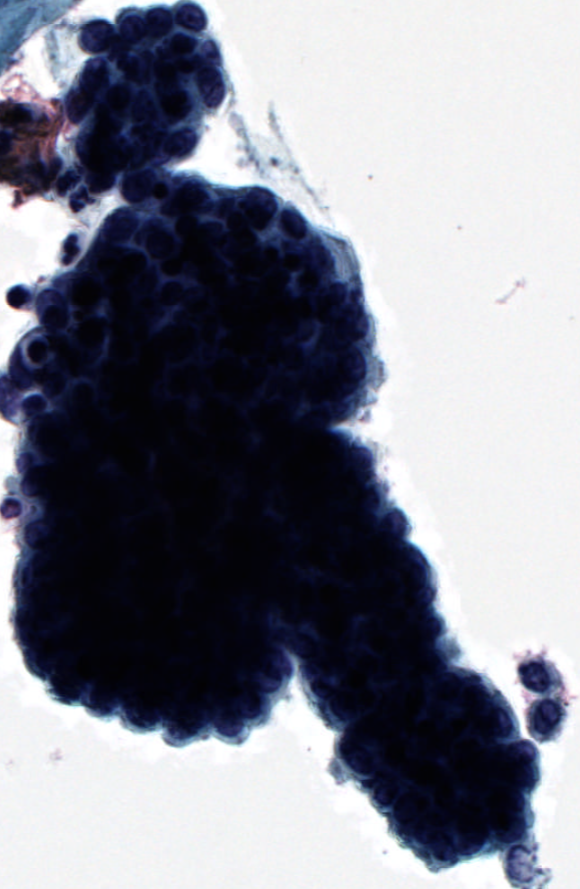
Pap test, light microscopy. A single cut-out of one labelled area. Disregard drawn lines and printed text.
Endometrial cells.